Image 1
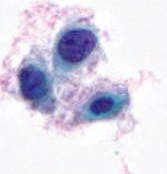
Cervical cytology, Papanicolaou stain.
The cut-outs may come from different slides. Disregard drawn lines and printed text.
The finding here is high-grade squamous intraepithelial lesion (HSIL).
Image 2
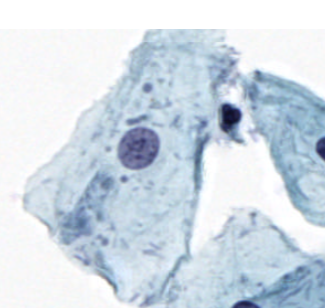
Interpretation: intermediate squamous cell(s).
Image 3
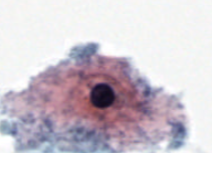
This shows shift in flora suggestive of bacterial vaginosis.
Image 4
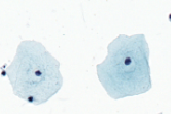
Seen here: superficial squamous cell(s) (category: normal cellular component).